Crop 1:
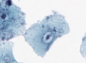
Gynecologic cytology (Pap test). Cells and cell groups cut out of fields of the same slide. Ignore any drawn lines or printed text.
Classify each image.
Squamous cell(s) with a perinuclear halo.
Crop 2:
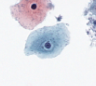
Squamous cell(s) with a perinuclear halo.
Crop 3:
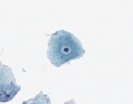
This shows squamous cell(s) with a perinuclear halo.
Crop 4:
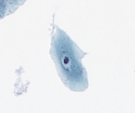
Interpretation: squamous cell(s) with a perinuclear halo.
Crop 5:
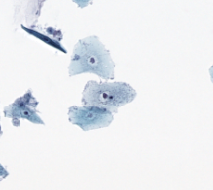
Interpretation: squamous cell(s) with a perinuclear halo.
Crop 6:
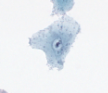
Interpretation: squamous cell(s) with a perinuclear halo.